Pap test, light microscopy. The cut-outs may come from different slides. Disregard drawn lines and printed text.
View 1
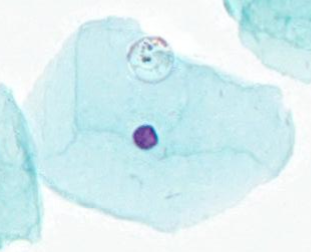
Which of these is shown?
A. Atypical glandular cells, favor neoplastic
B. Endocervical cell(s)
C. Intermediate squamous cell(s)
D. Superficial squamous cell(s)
D. Superficial squamous cell(s)
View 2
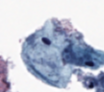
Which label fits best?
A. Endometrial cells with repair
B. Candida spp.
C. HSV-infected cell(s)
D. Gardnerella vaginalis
D. Gardnerella vaginalis